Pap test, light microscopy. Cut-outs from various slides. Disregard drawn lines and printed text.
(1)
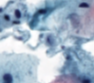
The finding here is Trichomonas vaginalis.
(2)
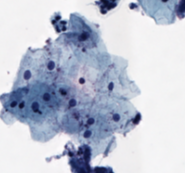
Seen here: Gardnerella vaginalis (shift in flora suggestive of bacterial vaginosis) (category: organism).
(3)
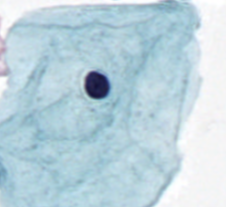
Superficial squamous cell(s). Category: normal cellular component.
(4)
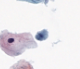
Trichomonas vaginalis.
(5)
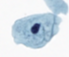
Atypical squamous cells of undetermined significance (ASC-US).